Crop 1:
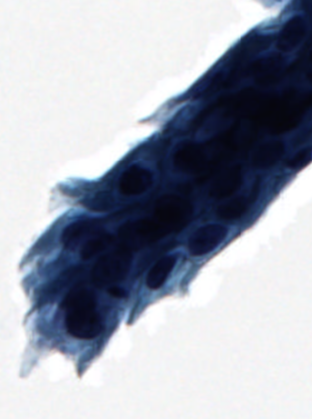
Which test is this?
Cervical Pap test under the microscope.
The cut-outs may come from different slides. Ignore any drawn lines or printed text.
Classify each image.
Endocervical cell(s).
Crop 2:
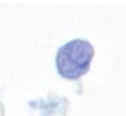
Interpretation: lymphocyte(s).
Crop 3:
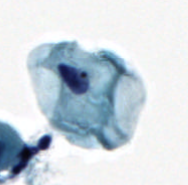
Read as intermediate squamous cell(s).
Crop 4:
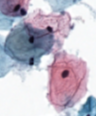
Seen here: superficial squamous cell(s) (category: normal cellular component).
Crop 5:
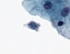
Seen here: Trichomonas vaginalis (category: organism).
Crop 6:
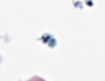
Trichomonas vaginalis.
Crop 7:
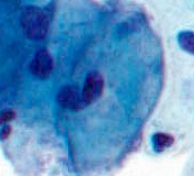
Interpretation: intermediate squamous cell(s).
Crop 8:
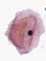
Read as superficial squamous cell(s).